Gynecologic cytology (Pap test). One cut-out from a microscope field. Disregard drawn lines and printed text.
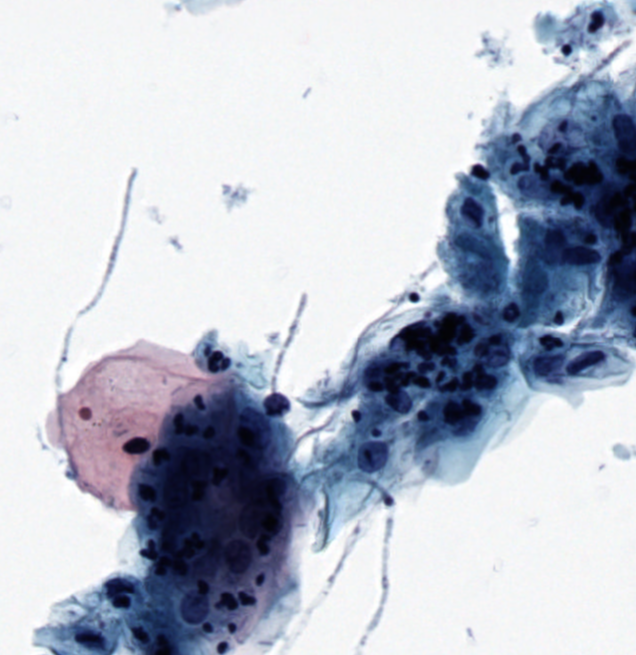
Finding: Candida spp.
Category: organism